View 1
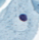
Cervical cytology, Papanicolaou stain.
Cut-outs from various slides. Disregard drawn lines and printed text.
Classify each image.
Interpretation: intermediate squamous cell(s).
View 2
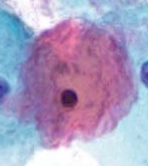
Interpretation: superficial squamous cell(s).
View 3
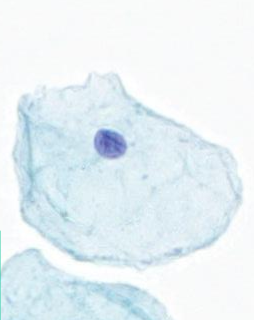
Intermediate squamous cell(s).
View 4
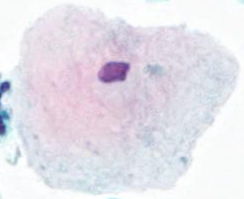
The finding here is superficial squamous cell(s).